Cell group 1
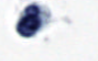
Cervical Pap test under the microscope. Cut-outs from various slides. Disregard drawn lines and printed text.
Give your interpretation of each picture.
The finding here is neutrophil(s).
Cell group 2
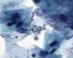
Fungal organisms morphologically consistent with Candida spp.